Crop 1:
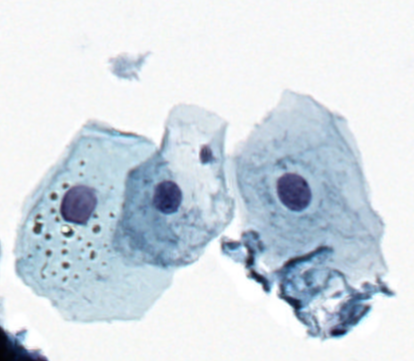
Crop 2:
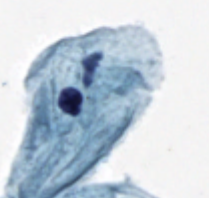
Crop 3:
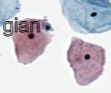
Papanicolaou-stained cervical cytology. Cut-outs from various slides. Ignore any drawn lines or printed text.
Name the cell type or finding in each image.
Crop 1: intermediate squamous cell(s)
Crop 2: superficial squamous cell(s)
Crop 3: superficial squamous cell(s)